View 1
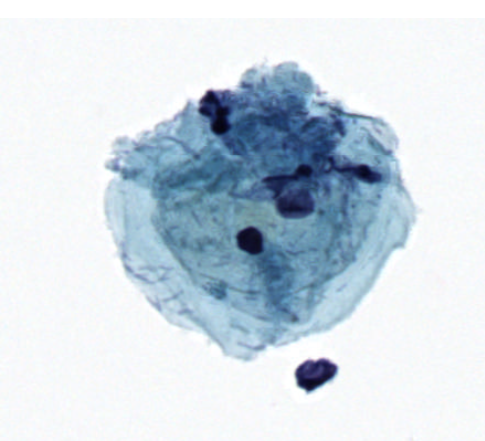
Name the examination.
Papanicolaou-stained cervical cytology.
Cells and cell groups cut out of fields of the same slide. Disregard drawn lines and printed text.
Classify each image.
Seen here: intermediate squamous cell(s) (category: normal cellular component).
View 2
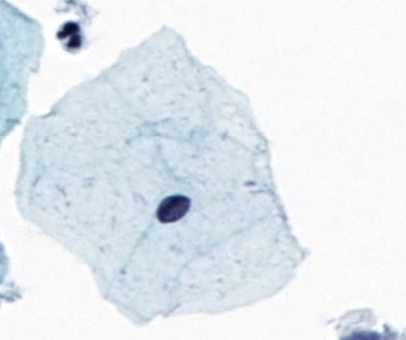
The finding here is intermediate squamous cell(s).
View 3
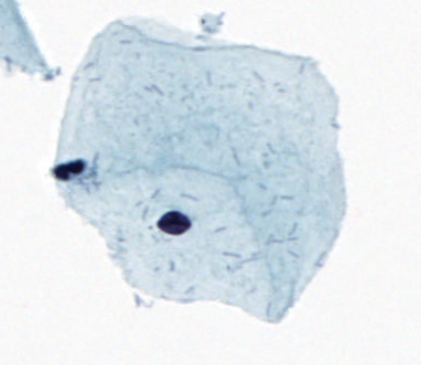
Interpretation: intermediate squamous cell(s).
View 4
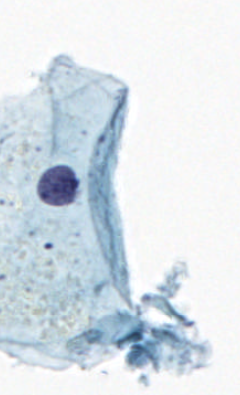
Interpretation: intermediate squamous cell(s).
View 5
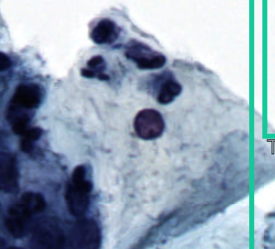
This shows intermediate squamous cell(s).
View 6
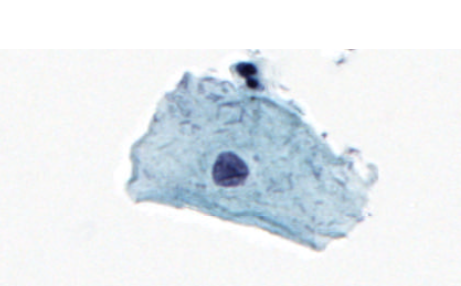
Intermediate squamous cell(s). Category: normal cellular component.
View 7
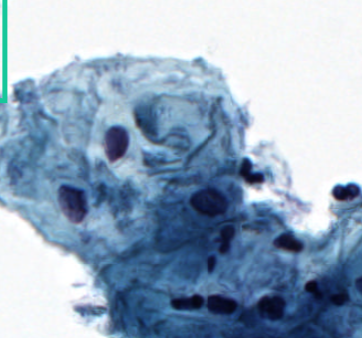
The finding here is intermediate squamous cell(s).
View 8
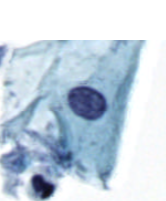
The finding here is intermediate squamous cell(s).